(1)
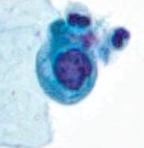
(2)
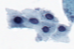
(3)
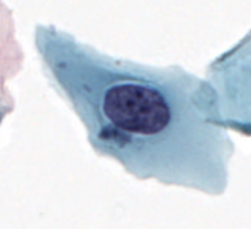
Cervical cytology, Papanicolaou stain.
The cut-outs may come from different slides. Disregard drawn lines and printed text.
Image 1: high-grade squamous intraepithelial lesion (HSIL)
Image 2: squamous metaplasia
Image 3: low-grade squamous intraepithelial lesion (LSIL)